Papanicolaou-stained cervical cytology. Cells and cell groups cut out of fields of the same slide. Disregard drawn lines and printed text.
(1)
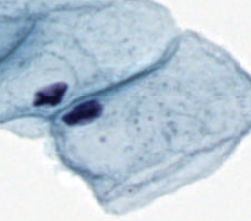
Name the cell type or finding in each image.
This shows intermediate squamous cell(s).
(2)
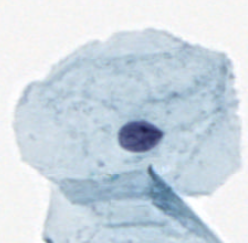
Seen here: intermediate squamous cell(s) (category: normal cellular component).
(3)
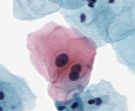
Atypical squamous cells of undetermined significance (ASC-US). Category: epithelial cell abnormality, squamous.
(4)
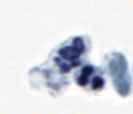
Polymorphonuclear neutrophil(s).